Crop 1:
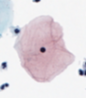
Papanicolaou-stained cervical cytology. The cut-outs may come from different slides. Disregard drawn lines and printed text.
The finding here is superficial squamous cell(s).
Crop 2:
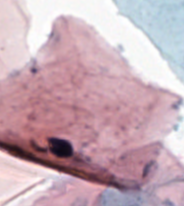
Interpretation: superficial squamous cell(s).
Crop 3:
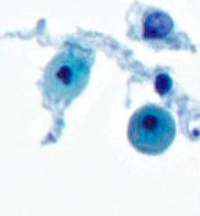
This shows squamous metaplasia.
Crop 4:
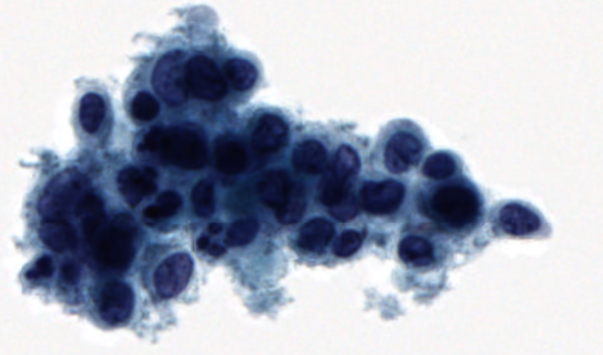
Interpretation: HSIL.
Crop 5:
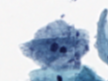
The finding here is shift in flora suggestive of bacterial vaginosis.
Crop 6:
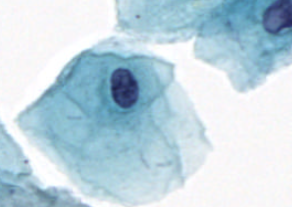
The finding here is intermediate squamous cell(s).
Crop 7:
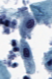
The finding here is atypical squamous cells of undetermined significance (ASC-US).
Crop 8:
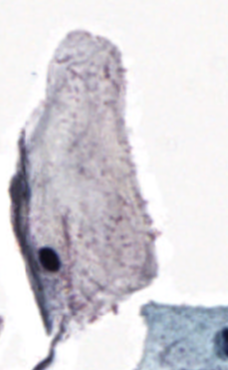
The finding here is superficial squamous cell(s).